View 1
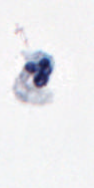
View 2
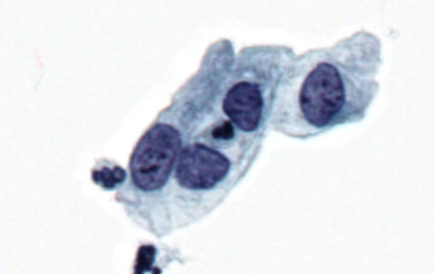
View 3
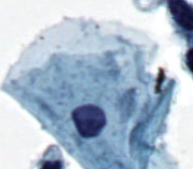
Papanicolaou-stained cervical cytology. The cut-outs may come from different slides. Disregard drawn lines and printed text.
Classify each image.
View 1: polymorphonuclear neutrophil(s)
View 2: ASC-H
View 3: intermediate squamous cell(s)